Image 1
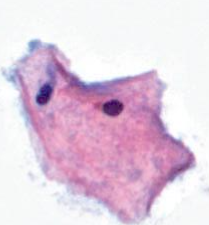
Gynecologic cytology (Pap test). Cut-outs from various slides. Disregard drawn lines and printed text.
{"finding": "superficial squamous cell(s)", "category": "normal cellular component"}
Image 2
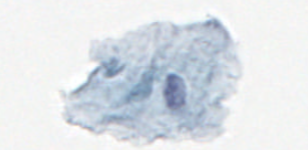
{"finding": "intermediate squamous cell(s)", "category": "normal cellular component"}
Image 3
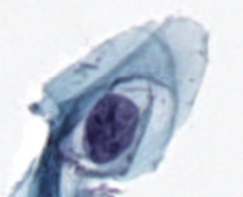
{"finding": "LSIL", "category": "epithelial cell abnormality, squamous"}
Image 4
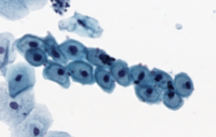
{"finding": "squamous metaplasia", "category": "non-neoplastic finding"}
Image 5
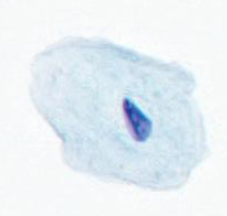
{"finding": "superficial squamous cell(s)", "category": "normal cellular component"}
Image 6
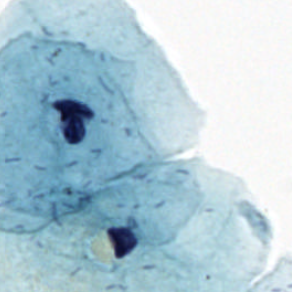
{"finding": "superficial squamous cell(s)", "category": "normal cellular component"}